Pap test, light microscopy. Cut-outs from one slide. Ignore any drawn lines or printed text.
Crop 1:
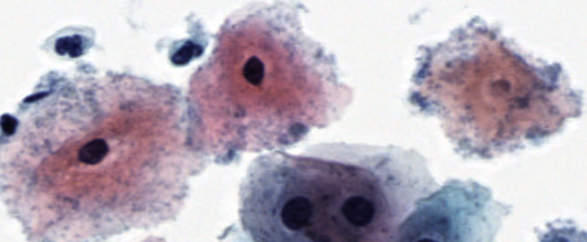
Seen here: Gardnerella vaginalis (shift in flora suggestive of bacterial vaginosis) (category: organism).
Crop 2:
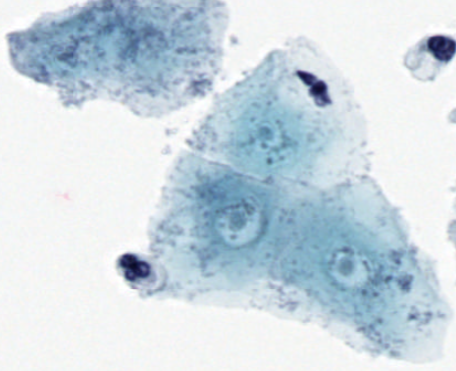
Read as Gardnerella vaginalis (shift in flora suggestive of bacterial vaginosis).
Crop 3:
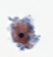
Gardnerella vaginalis (shift in flora suggestive of bacterial vaginosis). Category: organism.
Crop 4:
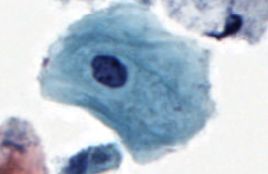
Seen here: intermediate squamous cell(s) (category: normal cellular component).
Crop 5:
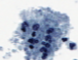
This shows neutrophil(s).